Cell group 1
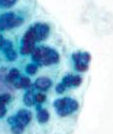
Gynecologic cytology (Pap test).
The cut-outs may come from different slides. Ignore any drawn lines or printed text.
Finding: neutrophil(s)
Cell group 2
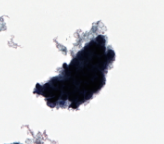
Finding: high-grade squamous intraepithelial lesion (HSIL)
Category: epithelial cell abnormality, squamous
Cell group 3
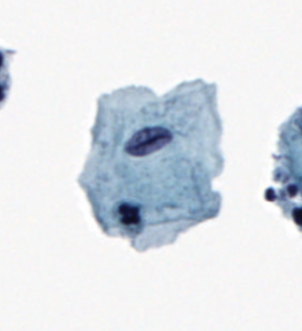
Finding: intermediate squamous cell(s)
Category: normal cellular component
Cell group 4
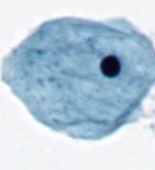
Finding: superficial squamous cell(s)
Category: normal cellular component
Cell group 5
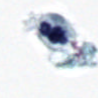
Finding: neutrophil(s)